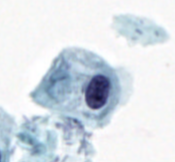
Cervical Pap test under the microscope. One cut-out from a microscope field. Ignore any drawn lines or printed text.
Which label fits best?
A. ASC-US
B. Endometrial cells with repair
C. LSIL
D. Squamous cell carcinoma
A. ASC-US